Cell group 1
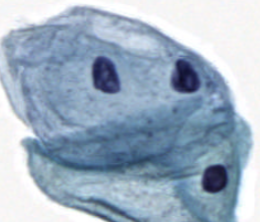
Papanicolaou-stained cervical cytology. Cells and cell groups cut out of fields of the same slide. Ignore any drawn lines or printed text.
{"finding": "intermediate squamous cell(s)", "category": "normal cellular component"}
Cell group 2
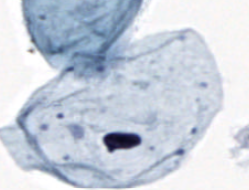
{"finding": "superficial squamous cell(s)", "category": "normal cellular component"}
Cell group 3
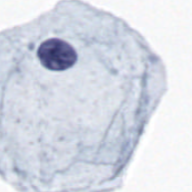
{"finding": "intermediate squamous cell(s)", "category": "normal cellular component"}
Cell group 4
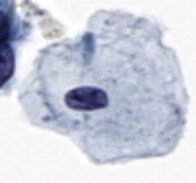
{"finding": "intermediate squamous cell(s)", "category": "normal cellular component"}
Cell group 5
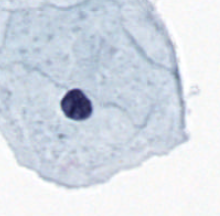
{"finding": "intermediate squamous cell(s)", "category": "normal cellular component"}
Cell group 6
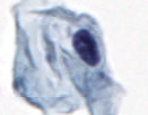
{"finding": "intermediate squamous cell(s)", "category": "normal cellular component"}
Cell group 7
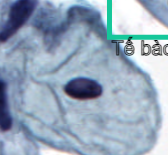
{"finding": "intermediate squamous cell(s)", "category": "normal cellular component"}
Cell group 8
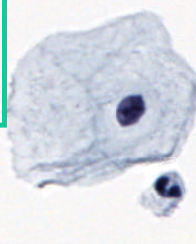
{"finding": "intermediate squamous cell(s)", "category": "normal cellular component"}